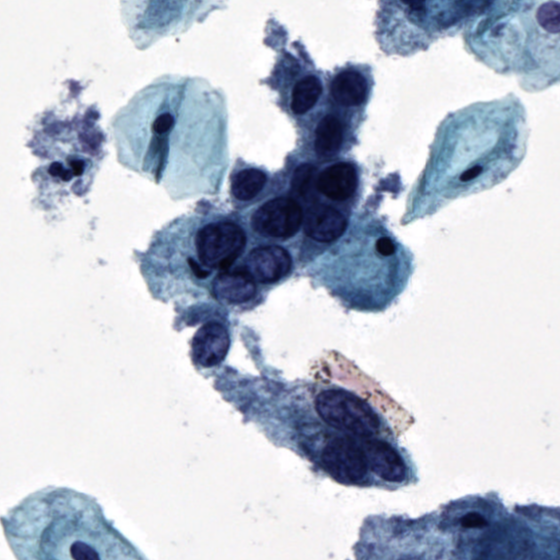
Papanicolaou-stained cervical cytology.
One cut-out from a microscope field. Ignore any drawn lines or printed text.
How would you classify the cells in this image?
Seen here: HSIL (category: epithelial cell abnormality, squamous).